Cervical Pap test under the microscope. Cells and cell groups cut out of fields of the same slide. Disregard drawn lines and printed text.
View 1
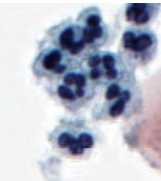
Read as neutrophil(s).
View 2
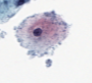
Seen here: shift in flora suggestive of bacterial vaginosis (category: organism).
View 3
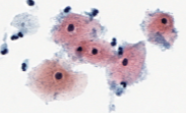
Read as shift in flora suggestive of bacterial vaginosis.
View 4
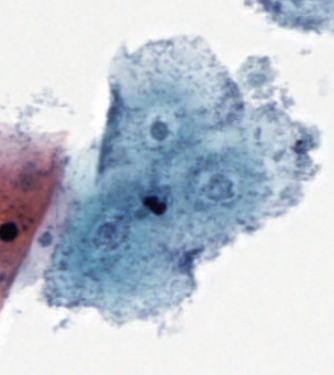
This shows shift in flora suggestive of bacterial vaginosis.